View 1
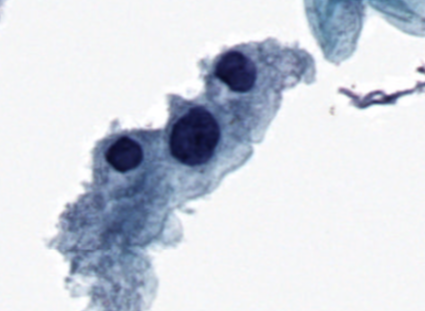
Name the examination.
Pap test, light microscopy.
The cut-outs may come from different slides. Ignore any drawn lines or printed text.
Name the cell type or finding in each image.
Low-grade squamous intraepithelial lesion (LSIL). Category: epithelial cell abnormality, squamous.
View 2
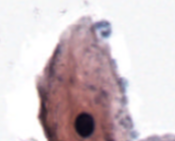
Superficial squamous cell(s). Category: normal cellular component.
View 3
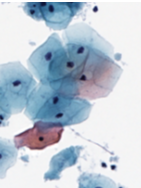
Interpretation: fungal organisms morphologically consistent with Candida spp.
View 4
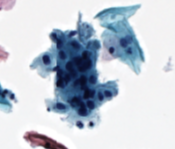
Read as squamous metaplasia.
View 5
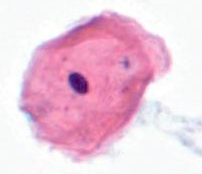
Interpretation: superficial squamous cell(s).
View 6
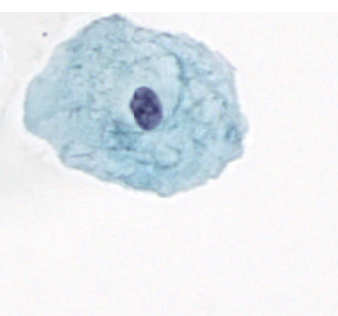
Interpretation: intermediate squamous cell(s).
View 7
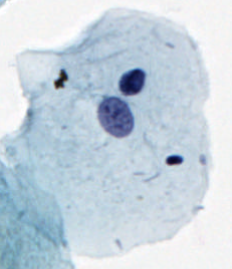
Read as intermediate squamous cell(s).
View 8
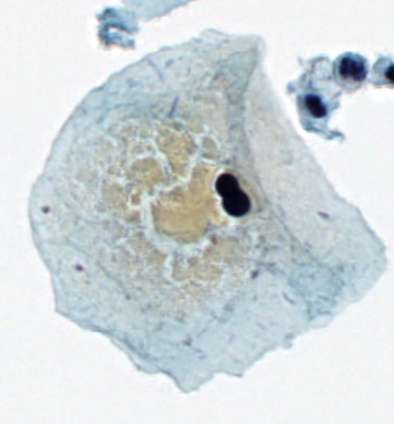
Intermediate squamous cell(s).